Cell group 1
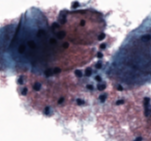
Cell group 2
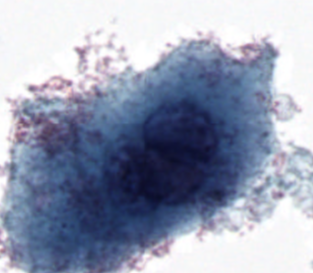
Cervical cytology, Papanicolaou stain.
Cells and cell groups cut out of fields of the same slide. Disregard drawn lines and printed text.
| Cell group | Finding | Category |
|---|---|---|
| 1 | Gardnerella vaginalis (shift in flora suggestive of bacterial vaginosis) | organism |
| 2 | cell(s) infected with herpes simplex virus (HSV) | organism |